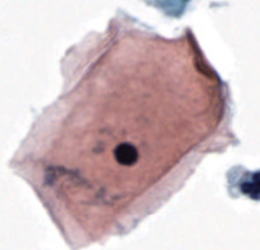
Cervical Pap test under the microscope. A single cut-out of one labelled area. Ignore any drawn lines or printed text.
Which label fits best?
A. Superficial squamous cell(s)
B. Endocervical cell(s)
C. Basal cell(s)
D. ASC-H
A. Superficial squamous cell(s)